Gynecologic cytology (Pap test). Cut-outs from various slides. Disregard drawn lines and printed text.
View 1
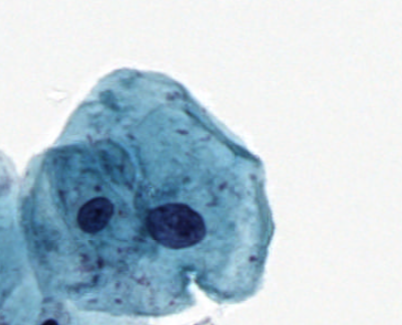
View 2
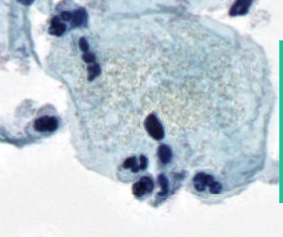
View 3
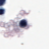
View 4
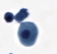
{"view_1": "intermediate squamous cell(s)", "view_2": "intermediate squamous cell(s)", "view_3": "lymphocyte(s)", "view_4": "parabasal cell(s)"}